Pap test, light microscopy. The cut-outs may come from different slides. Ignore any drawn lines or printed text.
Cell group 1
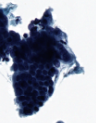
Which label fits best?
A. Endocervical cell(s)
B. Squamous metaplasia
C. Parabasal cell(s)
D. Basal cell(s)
A. Endocervical cell(s)
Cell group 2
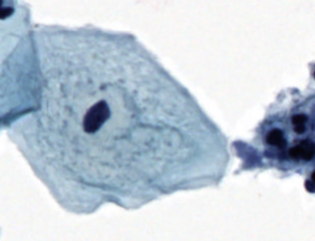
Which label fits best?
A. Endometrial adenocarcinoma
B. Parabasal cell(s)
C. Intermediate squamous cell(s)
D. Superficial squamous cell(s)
C. Intermediate squamous cell(s)
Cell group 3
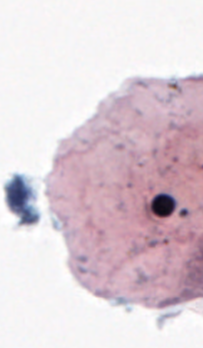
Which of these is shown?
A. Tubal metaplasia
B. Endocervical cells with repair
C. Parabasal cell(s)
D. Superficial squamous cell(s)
D. Superficial squamous cell(s)